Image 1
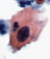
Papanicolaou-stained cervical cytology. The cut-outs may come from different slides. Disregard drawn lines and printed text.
Atypical squamous cells of undetermined significance (ASC-US).
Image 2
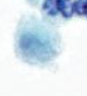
Read as Trichomonas vaginalis.
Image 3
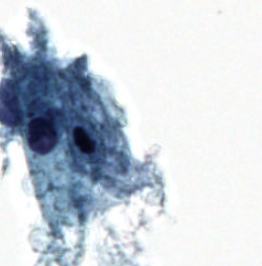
Intermediate squamous cell(s).
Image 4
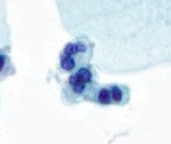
Read as neutrophil(s).
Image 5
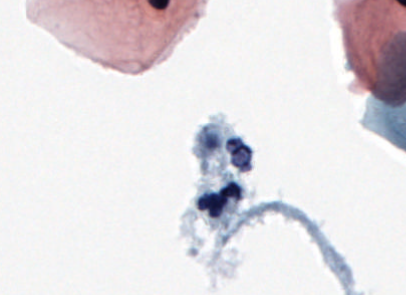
Interpretation: Trichomonas vaginalis.
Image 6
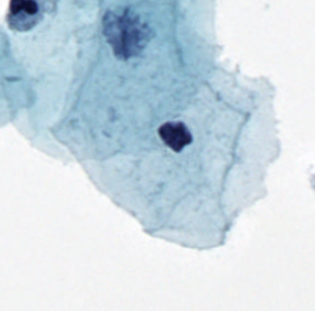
Read as intermediate squamous cell(s).